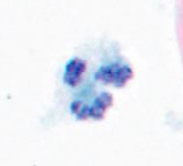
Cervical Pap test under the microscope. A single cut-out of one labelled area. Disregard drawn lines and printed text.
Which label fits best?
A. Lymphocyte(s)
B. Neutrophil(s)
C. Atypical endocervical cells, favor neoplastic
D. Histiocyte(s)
B. Neutrophil(s)